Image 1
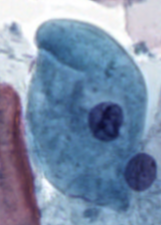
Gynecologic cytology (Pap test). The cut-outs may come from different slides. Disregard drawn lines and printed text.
Intermediate squamous cell(s).
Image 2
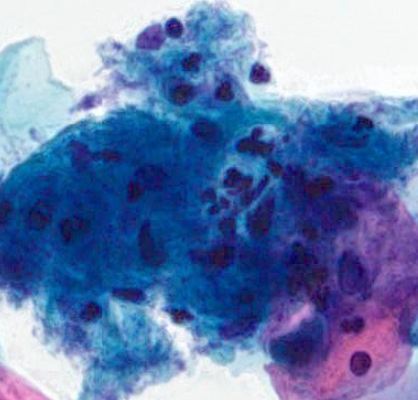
Read as Gardnerella vaginalis (shift in flora suggestive of bacterial vaginosis).
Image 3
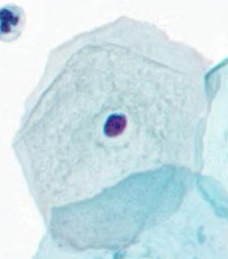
Seen here: superficial squamous cell(s) (category: normal cellular component).
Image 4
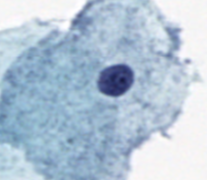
Seen here: intermediate squamous cell(s) (category: normal cellular component).